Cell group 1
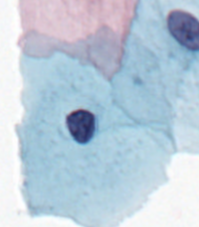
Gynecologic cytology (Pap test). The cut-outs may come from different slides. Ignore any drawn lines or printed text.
{"finding": "intermediate squamous cell(s)", "category": "normal cellular component"}
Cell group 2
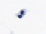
{"finding": "neutrophil(s)"}